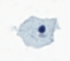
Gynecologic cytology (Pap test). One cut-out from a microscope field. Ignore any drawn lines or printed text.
This shows superficial squamous cell(s).